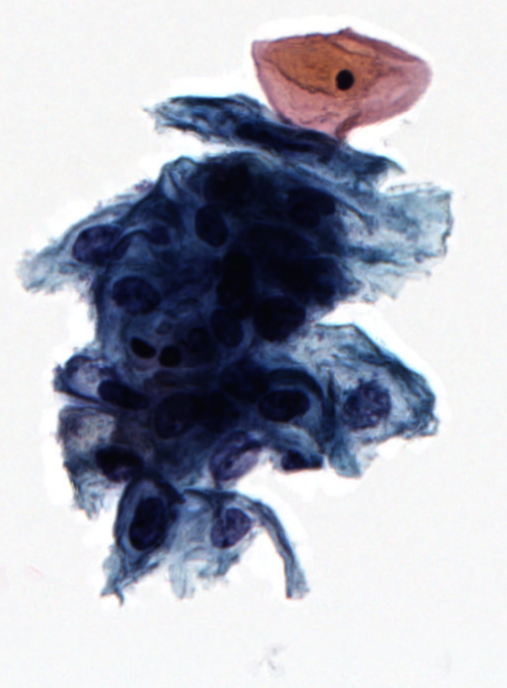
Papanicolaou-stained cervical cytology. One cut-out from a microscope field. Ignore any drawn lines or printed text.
Finding: LSIL
Category: epithelial cell abnormality, squamous